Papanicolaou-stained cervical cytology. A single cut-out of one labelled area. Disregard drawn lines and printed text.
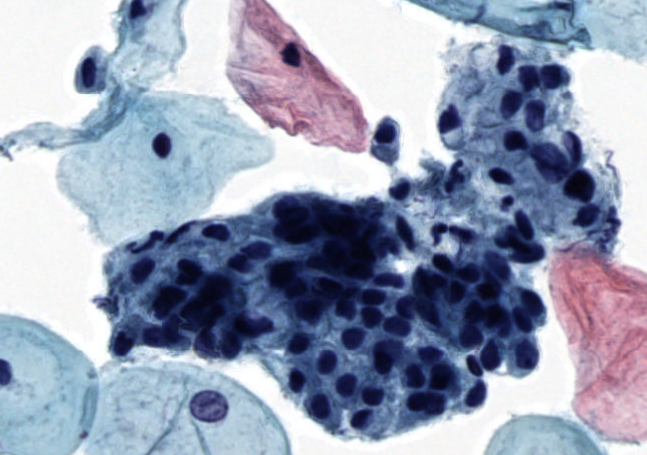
Read as endocervical cell(s).